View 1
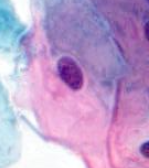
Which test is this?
Cervical cytology, Papanicolaou stain.
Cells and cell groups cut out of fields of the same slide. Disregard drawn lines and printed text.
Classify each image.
This shows superficial squamous cell(s).
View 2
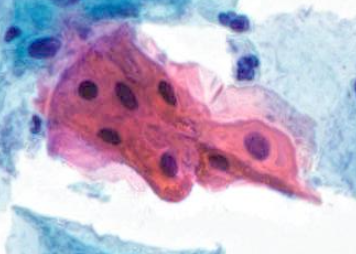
The finding here is superficial squamous cell(s).
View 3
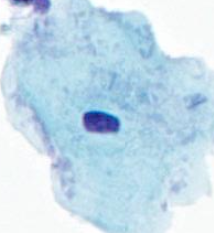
The finding here is superficial squamous cell(s).